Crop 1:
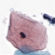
Pap test, light microscopy.
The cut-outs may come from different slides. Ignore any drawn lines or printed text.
This shows superficial squamous cell(s).
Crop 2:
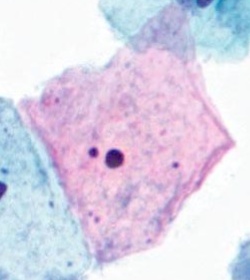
Interpretation: superficial squamous cell(s).
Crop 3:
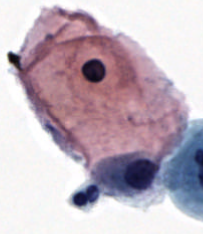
Read as superficial squamous cell(s).
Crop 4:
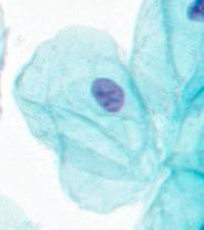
The finding here is intermediate squamous cell(s).
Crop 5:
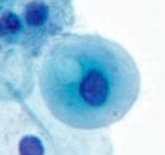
Read as parabasal cell(s).
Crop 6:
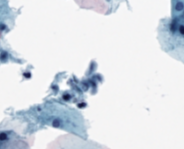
The finding here is Trichomonas vaginalis.